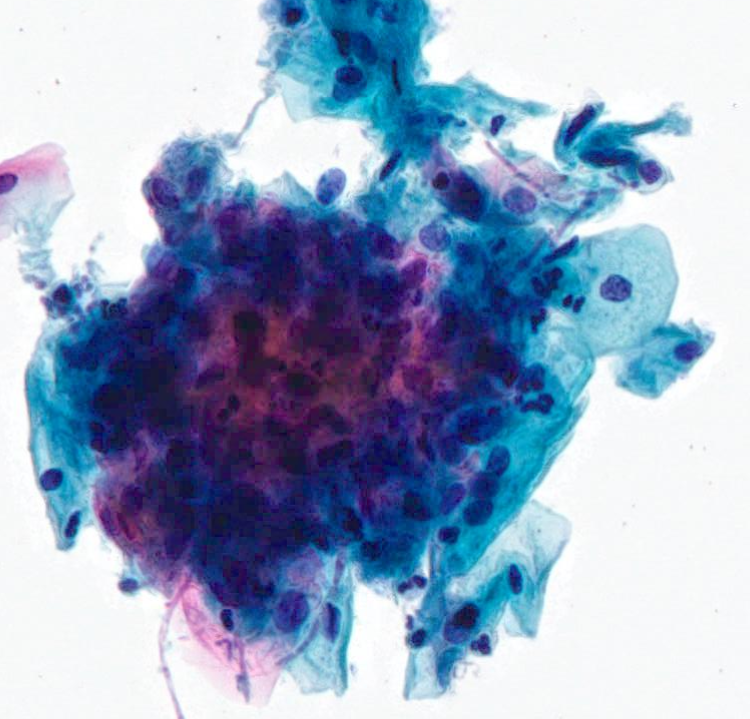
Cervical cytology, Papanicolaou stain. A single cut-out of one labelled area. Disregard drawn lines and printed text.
Candida spp.